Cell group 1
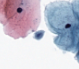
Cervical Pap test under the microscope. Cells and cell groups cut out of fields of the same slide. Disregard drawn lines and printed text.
{"finding": "Trichomonas vaginalis", "category": "organism"}
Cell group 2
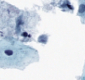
{"finding": "Trichomonas vaginalis", "category": "organism"}
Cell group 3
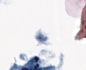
{"finding": "Trichomonas vaginalis", "category": "organism"}
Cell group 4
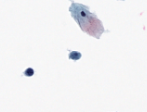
{"finding": "Trichomonas vaginalis", "category": "organism"}
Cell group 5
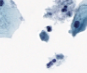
{"finding": "Trichomonas vaginalis", "category": "organism"}
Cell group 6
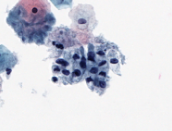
{"finding": "endocervical cell(s)", "category": "normal cellular component"}
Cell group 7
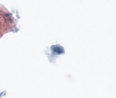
{"finding": "Trichomonas vaginalis", "category": "organism"}
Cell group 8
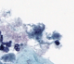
{"finding": "Trichomonas vaginalis", "category": "organism"}